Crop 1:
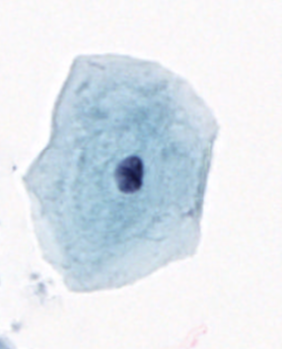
Gynecologic cytology (Pap test).
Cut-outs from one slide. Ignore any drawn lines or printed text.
Finding: intermediate squamous cell(s)
Category: normal cellular component
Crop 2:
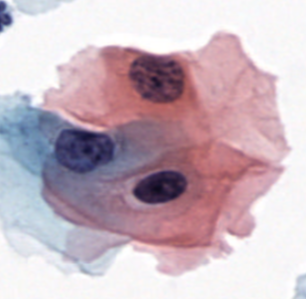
Finding: LSIL
Category: epithelial cell abnormality, squamous
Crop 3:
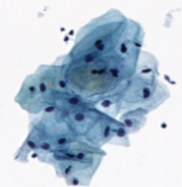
Finding: intermediate squamous cell(s)
Category: normal cellular component
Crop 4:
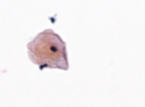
Finding: superficial squamous cell(s)
Category: normal cellular component
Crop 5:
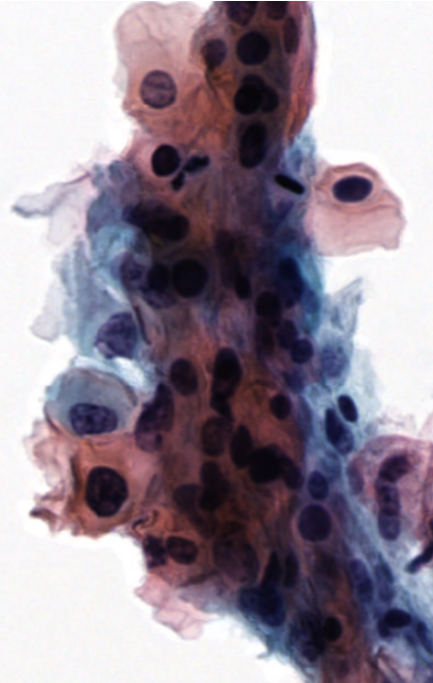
Finding: LSIL
Category: epithelial cell abnormality, squamous
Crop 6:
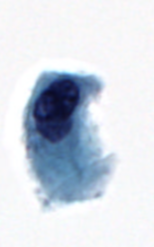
Finding: LSIL
Category: epithelial cell abnormality, squamous
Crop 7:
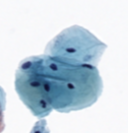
Finding: intermediate squamous cell(s)
Category: normal cellular component
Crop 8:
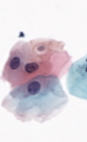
Finding: LSIL
Category: epithelial cell abnormality, squamous